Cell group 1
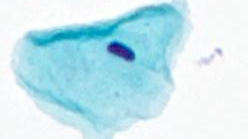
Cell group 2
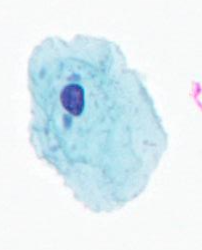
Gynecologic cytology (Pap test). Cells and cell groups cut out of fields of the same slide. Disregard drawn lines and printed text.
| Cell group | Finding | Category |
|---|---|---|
| 1 | superficial squamous cell(s) | normal cellular component |
| 2 | intermediate squamous cell(s) | normal cellular component |